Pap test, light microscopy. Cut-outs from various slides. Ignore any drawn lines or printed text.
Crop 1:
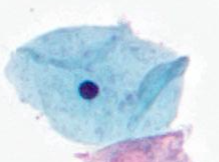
Seen here: superficial squamous cell(s) (category: normal cellular component).
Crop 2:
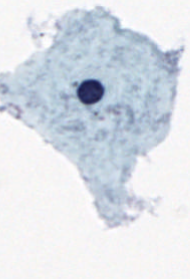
The finding here is superficial squamous cell(s).
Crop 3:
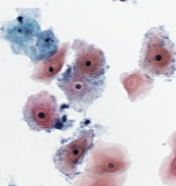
Seen here: shift in flora suggestive of bacterial vaginosis (category: organism).
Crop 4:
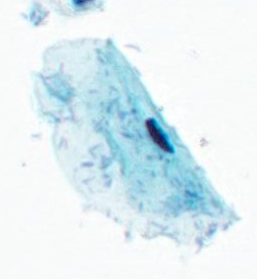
Seen here: superficial squamous cell(s) (category: normal cellular component).
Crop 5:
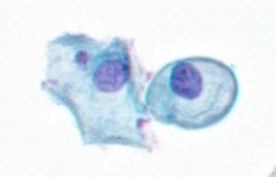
The finding here is atypical squamous cells of undetermined significance (ASC-US).
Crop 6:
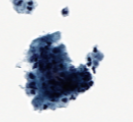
This shows polymorphonuclear neutrophil(s).